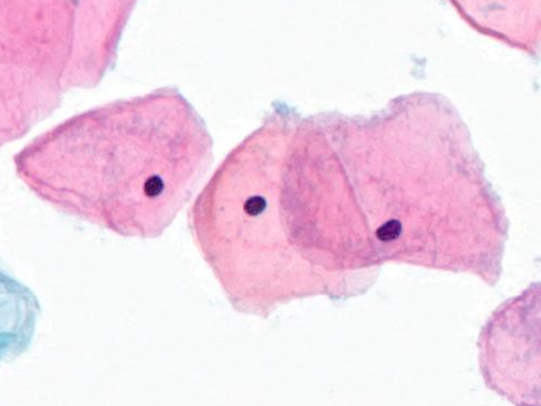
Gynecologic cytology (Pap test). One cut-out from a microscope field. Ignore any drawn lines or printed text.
Finding: superficial squamous cell(s)
Category: normal cellular component